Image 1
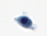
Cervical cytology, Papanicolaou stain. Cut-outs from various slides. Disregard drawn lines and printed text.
The finding here is squamous metaplasia.
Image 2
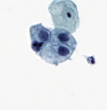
Read as low-grade squamous intraepithelial lesion (LSIL).
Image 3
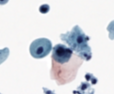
Seen here: squamous metaplasia (category: non-neoplastic finding).
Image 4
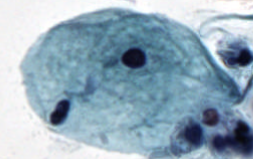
Read as superficial squamous cell(s).
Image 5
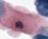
Superficial squamous cell(s).
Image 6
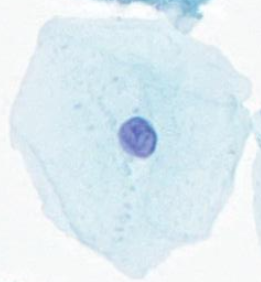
This shows intermediate squamous cell(s).
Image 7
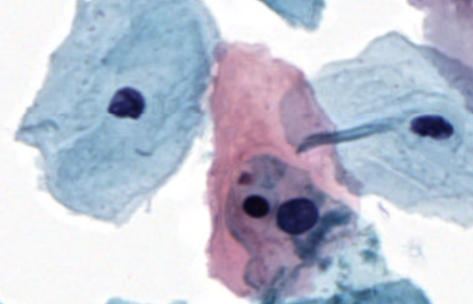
The finding here is superficial squamous cell(s).
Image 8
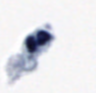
Read as polymorphonuclear neutrophil(s).